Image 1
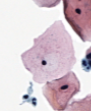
Papanicolaou-stained cervical cytology.
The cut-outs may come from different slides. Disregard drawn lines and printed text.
Read as superficial squamous cell(s).
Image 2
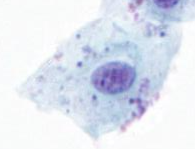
Interpretation: intermediate squamous cell(s).
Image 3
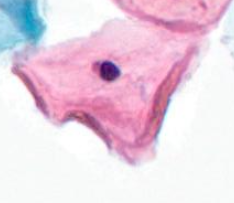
This shows superficial squamous cell(s).
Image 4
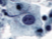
Seen here: squamous cell(s) with repair (category: non-neoplastic finding).
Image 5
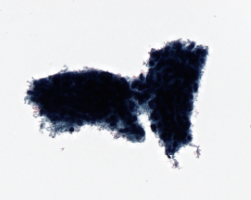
This shows atypical glandular cells, not otherwise specified (AGC-NOS).
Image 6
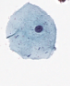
Read as intermediate squamous cell(s).